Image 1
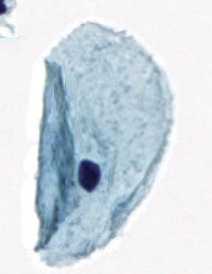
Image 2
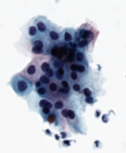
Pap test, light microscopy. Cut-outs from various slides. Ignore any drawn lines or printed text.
Image 1: intermediate squamous cell(s)
Image 2: HSIL